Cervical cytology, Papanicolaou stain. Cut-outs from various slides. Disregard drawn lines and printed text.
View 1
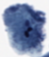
The finding here is Gardnerella vaginalis (shift in flora suggestive of bacterial vaginosis).
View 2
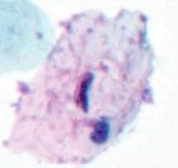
Superficial squamous cell(s). Category: normal cellular component.